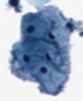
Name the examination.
Cervical cytology, Papanicolaou stain.
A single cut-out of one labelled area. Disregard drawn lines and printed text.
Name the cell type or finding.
Gardnerella vaginalis (shift in flora suggestive of bacterial vaginosis).